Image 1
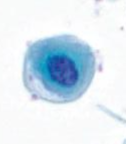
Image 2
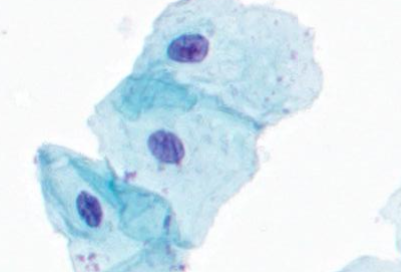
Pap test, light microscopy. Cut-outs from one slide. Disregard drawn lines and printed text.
Image 1: parabasal cell(s)
Image 2: intermediate squamous cell(s)